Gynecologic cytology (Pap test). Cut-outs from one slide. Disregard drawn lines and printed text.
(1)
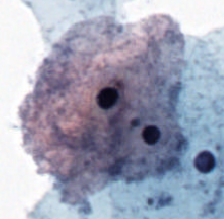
This shows Gardnerella vaginalis.
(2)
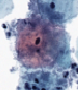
Seen here: Gardnerella vaginalis (category: organism).
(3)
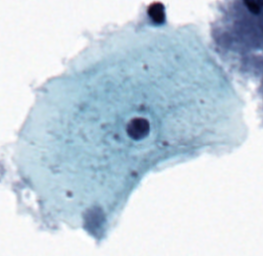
Superficial squamous cell(s). Category: normal cellular component.
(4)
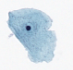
This shows intermediate squamous cell(s).
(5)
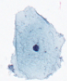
Interpretation: superficial squamous cell(s).